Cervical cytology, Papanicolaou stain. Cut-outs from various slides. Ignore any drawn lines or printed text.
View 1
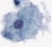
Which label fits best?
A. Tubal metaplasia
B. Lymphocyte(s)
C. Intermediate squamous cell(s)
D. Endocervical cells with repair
C. Intermediate squamous cell(s)
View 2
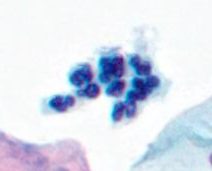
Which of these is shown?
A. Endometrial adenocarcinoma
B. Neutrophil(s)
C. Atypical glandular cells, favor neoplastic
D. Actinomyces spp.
B. Neutrophil(s)